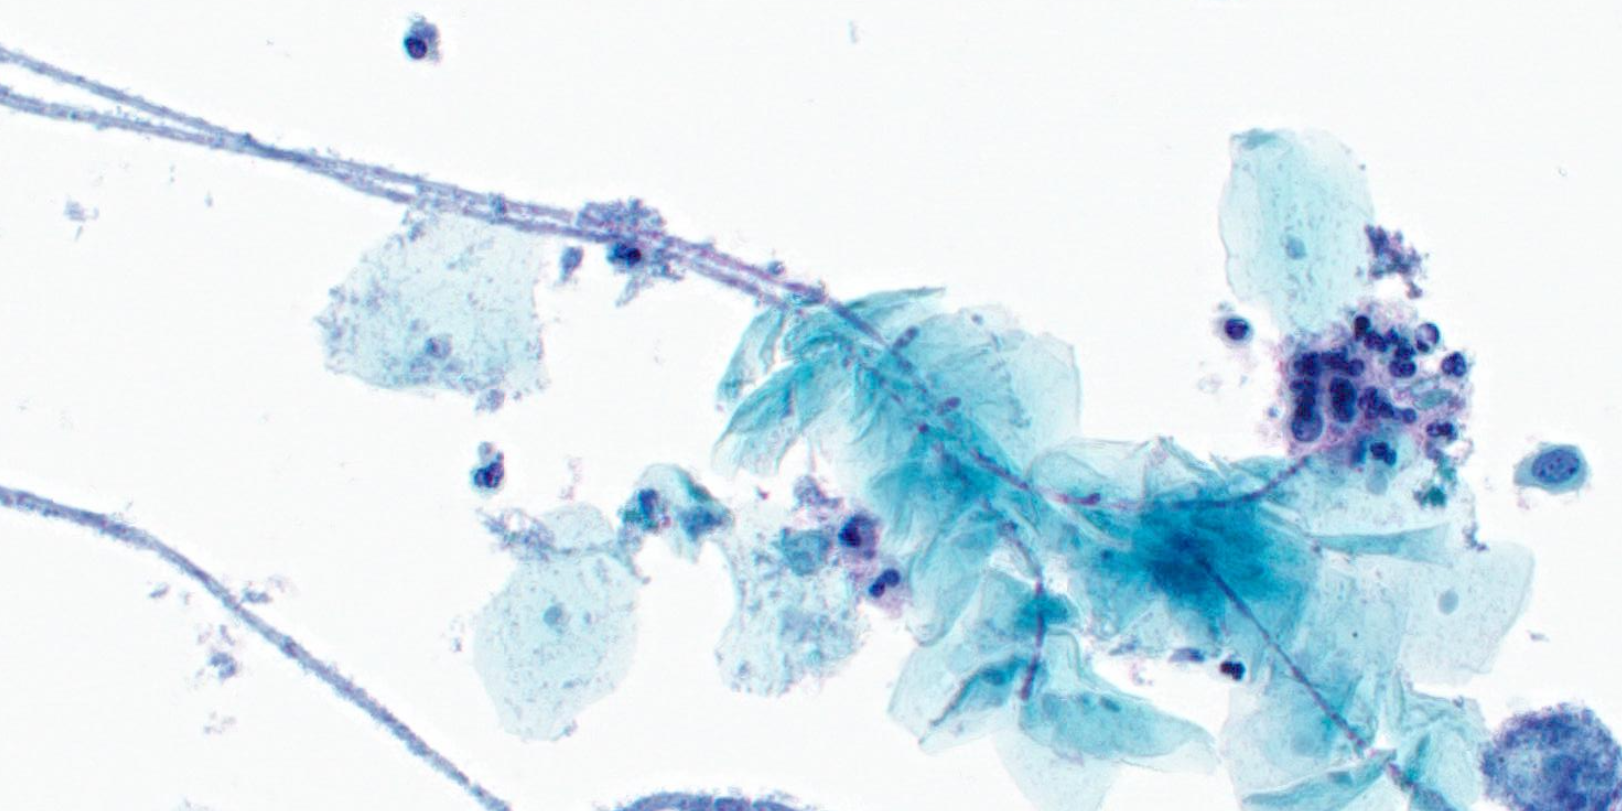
Papanicolaou-stained cervical cytology.
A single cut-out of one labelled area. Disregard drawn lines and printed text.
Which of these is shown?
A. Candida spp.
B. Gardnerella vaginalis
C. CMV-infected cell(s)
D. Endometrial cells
A. Candida spp.